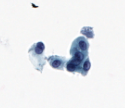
Gynecologic cytology (Pap test).
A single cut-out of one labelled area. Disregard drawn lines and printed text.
Atypical squamous cells, cannot exclude HSIL (ASC-H). Category: epithelial cell abnormality, squamous.